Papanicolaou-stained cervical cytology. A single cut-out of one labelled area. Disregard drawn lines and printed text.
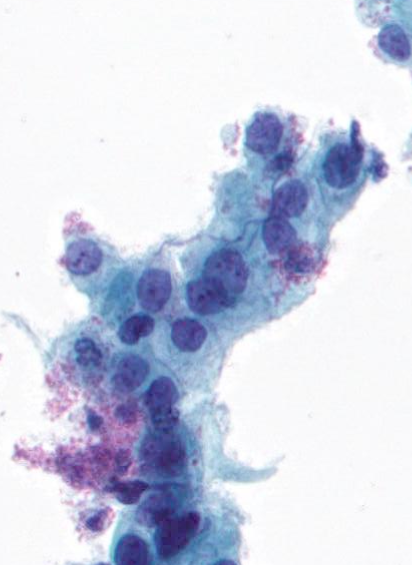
Atypical squamous cells, cannot exclude HSIL (ASC-H). Category: epithelial cell abnormality, squamous.